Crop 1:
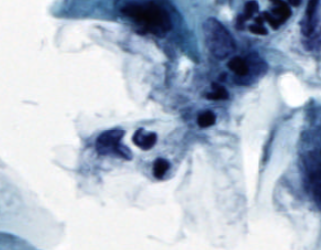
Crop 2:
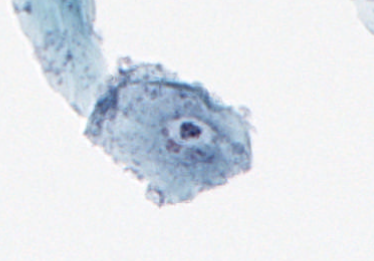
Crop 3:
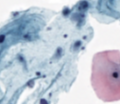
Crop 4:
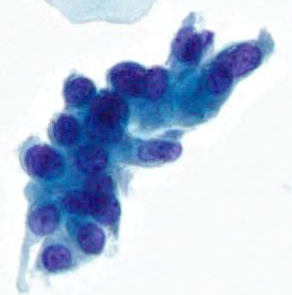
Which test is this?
Gynecologic cytology (Pap test).
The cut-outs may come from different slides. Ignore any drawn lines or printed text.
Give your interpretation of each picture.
Crop 1: squamous cell(s) with repair
Crop 2: squamous cell(s) with a perinuclear halo
Crop 3: Trichomonas vaginalis
Crop 4: endocervical cell(s)